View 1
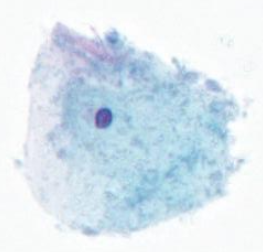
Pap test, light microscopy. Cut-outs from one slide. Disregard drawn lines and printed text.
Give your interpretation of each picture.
Gardnerella vaginalis.
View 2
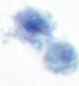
The finding here is Trichomonas vaginalis.
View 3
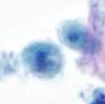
Trichomonas vaginalis.
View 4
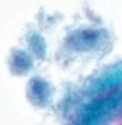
Trichomonas vaginalis. Category: organism.